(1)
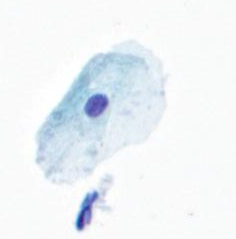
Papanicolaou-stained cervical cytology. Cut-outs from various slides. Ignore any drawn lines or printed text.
Seen here: intermediate squamous cell(s) (category: normal cellular component).
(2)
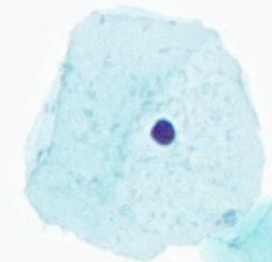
The finding here is superficial squamous cell(s).
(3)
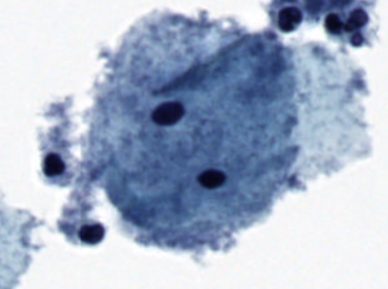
Seen here: Gardnerella vaginalis (shift in flora suggestive of bacterial vaginosis) (category: organism).
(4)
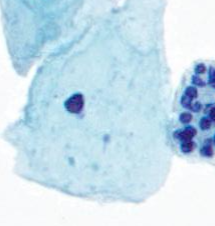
This shows superficial squamous cell(s).
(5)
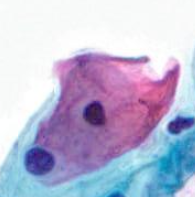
Read as superficial squamous cell(s).